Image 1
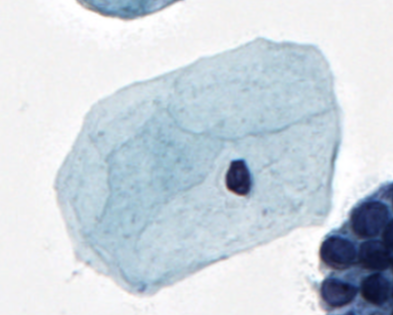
Cervical cytology, Papanicolaou stain.
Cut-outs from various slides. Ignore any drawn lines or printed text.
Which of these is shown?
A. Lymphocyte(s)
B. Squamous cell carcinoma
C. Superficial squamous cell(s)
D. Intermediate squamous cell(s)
C. Superficial squamous cell(s)
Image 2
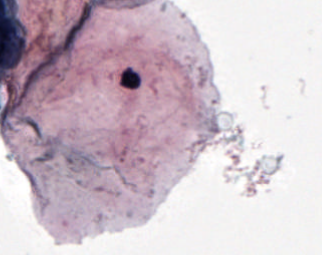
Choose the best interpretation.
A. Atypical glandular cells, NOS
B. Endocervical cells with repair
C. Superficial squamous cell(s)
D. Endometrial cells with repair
C. Superficial squamous cell(s)
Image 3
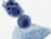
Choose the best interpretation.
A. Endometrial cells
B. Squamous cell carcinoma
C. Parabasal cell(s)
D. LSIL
C. Parabasal cell(s)